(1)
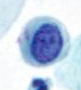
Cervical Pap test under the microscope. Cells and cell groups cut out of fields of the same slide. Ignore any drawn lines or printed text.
{"finding": "HSIL", "category": "epithelial cell abnormality, squamous"}
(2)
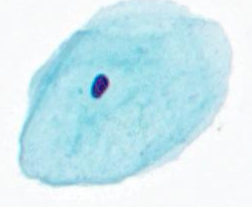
{"finding": "superficial squamous cell(s)", "category": "normal cellular component"}
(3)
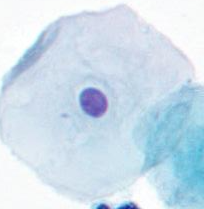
{"finding": "intermediate squamous cell(s)", "category": "normal cellular component"}
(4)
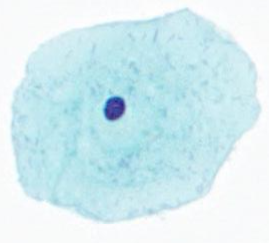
{"finding": "superficial squamous cell(s)", "category": "normal cellular component"}